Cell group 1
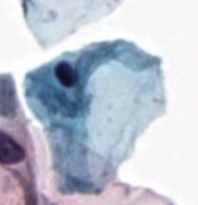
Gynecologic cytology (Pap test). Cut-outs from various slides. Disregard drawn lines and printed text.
Seen here: superficial squamous cell(s) (category: normal cellular component).
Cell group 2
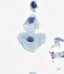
Interpretation: intermediate squamous cell(s).
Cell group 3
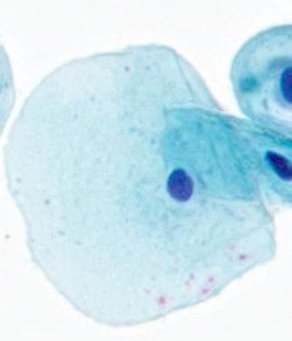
Intermediate squamous cell(s).
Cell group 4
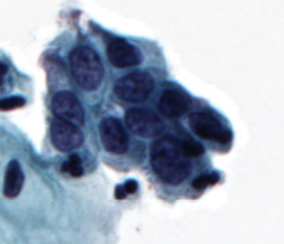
This shows HSIL.
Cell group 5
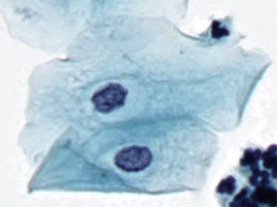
Interpretation: intermediate squamous cell(s).
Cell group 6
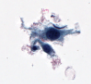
Squamous cell carcinoma (SCC).
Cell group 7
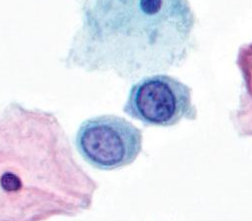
Atypical squamous cells, cannot exclude HSIL (ASC-H).
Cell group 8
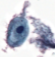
Parabasal cell(s).